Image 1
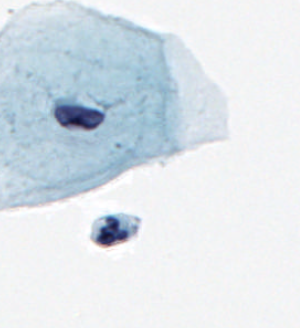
Gynecologic cytology (Pap test).
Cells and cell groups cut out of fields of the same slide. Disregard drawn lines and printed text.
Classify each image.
This shows intermediate squamous cell(s).
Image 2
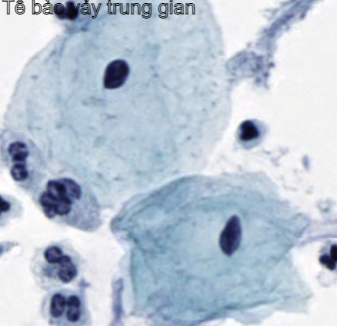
The finding here is superficial squamous cell(s).
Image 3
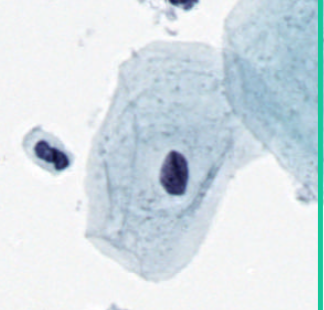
Seen here: intermediate squamous cell(s) (category: normal cellular component).